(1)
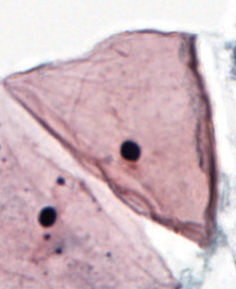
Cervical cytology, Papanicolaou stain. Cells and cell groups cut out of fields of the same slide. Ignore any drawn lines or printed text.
{"finding": "superficial squamous cell(s)", "category": "normal cellular component"}
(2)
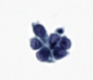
{"finding": "endometrial cells"}
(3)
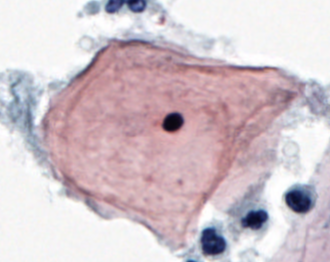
{"finding": "superficial squamous cell(s)", "category": "normal cellular component"}
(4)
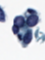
{"finding": "endometrial cells"}
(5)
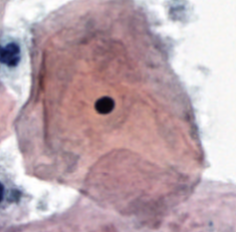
{"finding": "superficial squamous cell(s)", "category": "normal cellular component"}
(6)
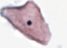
{"finding": "superficial squamous cell(s)", "category": "normal cellular component"}